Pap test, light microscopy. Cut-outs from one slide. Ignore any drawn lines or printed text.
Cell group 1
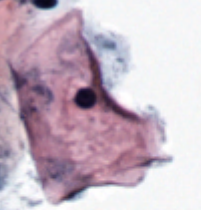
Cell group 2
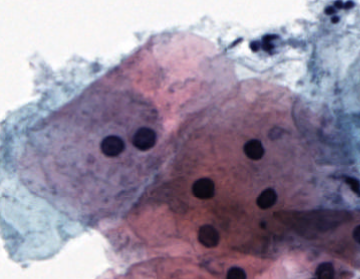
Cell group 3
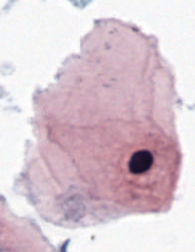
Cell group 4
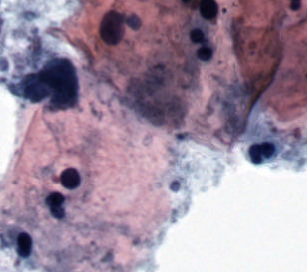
Cell group 1: superficial squamous cell(s)
Cell group 2: superficial squamous cell(s)
Cell group 3: superficial squamous cell(s)
Cell group 4: superficial squamous cell(s)